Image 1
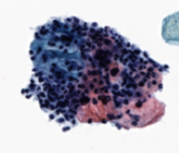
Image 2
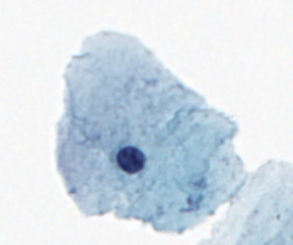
Cervical Pap test under the microscope.
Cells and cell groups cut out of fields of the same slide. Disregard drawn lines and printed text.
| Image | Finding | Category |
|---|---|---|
| 1 | neutrophil(s) | - |
| 2 | intermediate squamous cell(s) | normal cellular component |